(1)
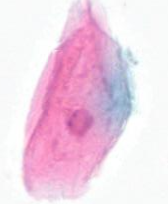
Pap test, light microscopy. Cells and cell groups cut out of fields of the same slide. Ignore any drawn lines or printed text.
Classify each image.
Read as superficial squamous cell(s).
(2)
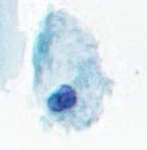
The finding here is intermediate squamous cell(s).
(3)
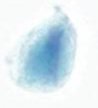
Trichomonas vaginalis. Category: organism.
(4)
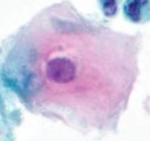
Superficial squamous cell(s).
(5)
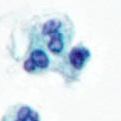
Neutrophil(s).